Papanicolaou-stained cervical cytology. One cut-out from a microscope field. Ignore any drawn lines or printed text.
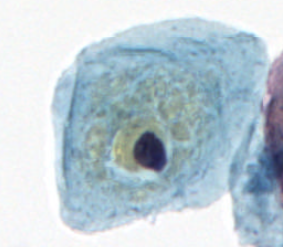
Finding: intermediate squamous cell(s)
Category: normal cellular component